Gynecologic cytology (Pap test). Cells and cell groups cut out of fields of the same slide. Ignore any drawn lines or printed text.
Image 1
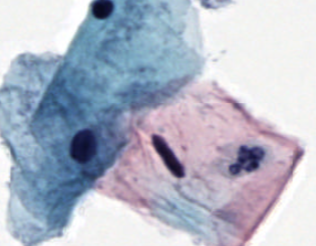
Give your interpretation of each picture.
Read as superficial squamous cell(s).
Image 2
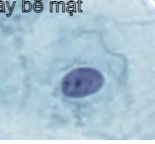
The finding here is intermediate squamous cell(s).
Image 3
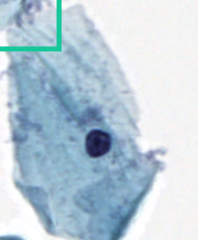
The finding here is intermediate squamous cell(s).